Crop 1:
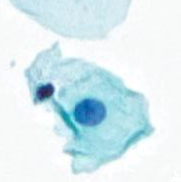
Gynecologic cytology (Pap test).
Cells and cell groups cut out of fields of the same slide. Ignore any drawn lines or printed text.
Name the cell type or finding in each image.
Interpretation: intermediate squamous cell(s).
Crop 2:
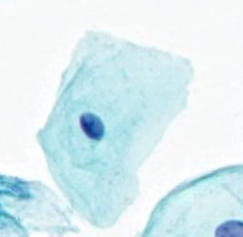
The finding here is intermediate squamous cell(s).
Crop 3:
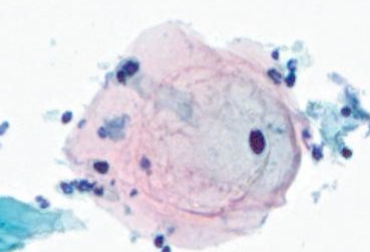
Read as superficial squamous cell(s).
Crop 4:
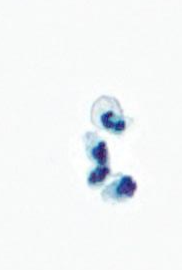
This shows polymorphonuclear neutrophil(s).
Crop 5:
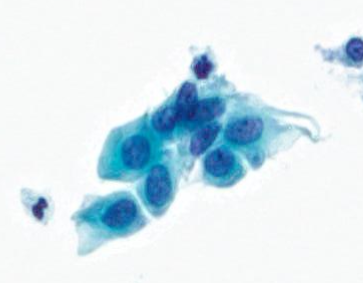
This shows squamous metaplasia.